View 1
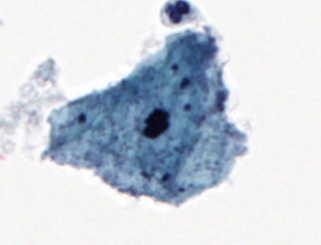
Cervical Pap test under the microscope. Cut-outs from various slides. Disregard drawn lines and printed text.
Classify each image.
The finding here is intermediate squamous cell(s).
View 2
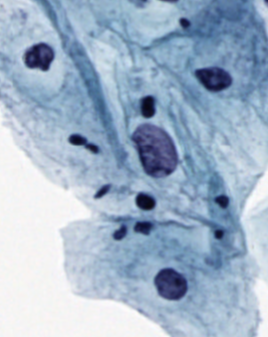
This shows intermediate squamous cell(s).
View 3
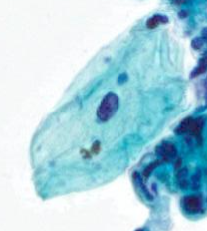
Seen here: superficial squamous cell(s) (category: normal cellular component).
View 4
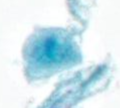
The finding here is Trichomonas vaginalis.
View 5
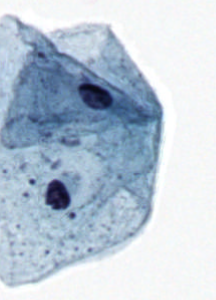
Interpretation: superficial squamous cell(s).
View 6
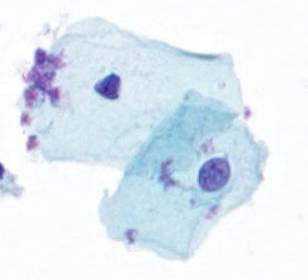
Interpretation: intermediate squamous cell(s).